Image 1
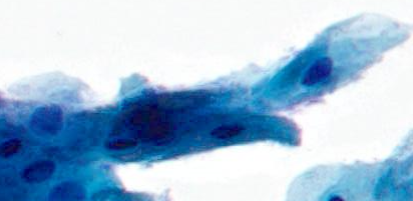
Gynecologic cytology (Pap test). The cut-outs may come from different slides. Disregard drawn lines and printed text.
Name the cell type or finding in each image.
Squamous metaplasia. Category: non-neoplastic finding.
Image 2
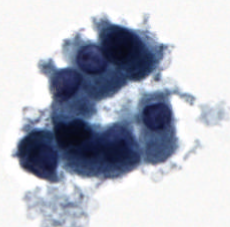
Interpretation: LSIL.
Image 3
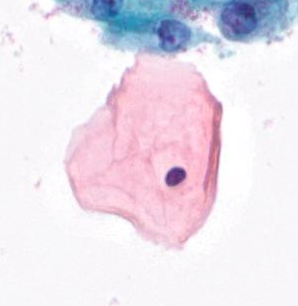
This shows superficial squamous cell(s).